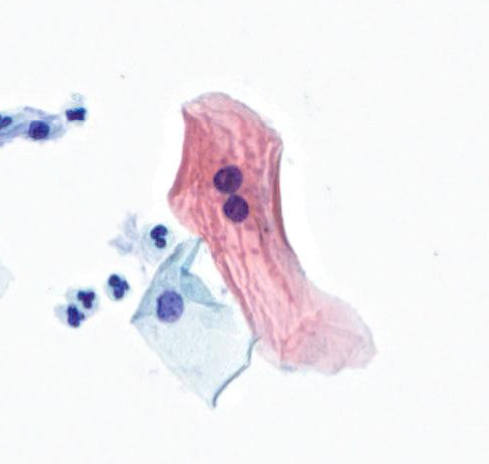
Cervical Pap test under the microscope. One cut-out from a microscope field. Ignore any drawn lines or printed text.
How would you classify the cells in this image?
Atypical squamous cells of undetermined significance (ASC-US). Category: epithelial cell abnormality, squamous.